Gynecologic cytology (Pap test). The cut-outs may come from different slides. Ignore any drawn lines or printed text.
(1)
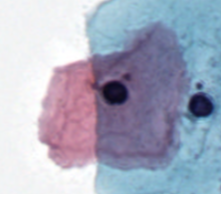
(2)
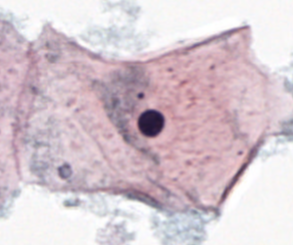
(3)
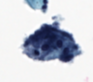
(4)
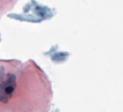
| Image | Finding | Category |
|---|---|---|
| 1 | superficial squamous cell(s) | normal cellular component |
| 2 | superficial squamous cell(s) | normal cellular component |
| 3 | shift in flora suggestive of bacterial vaginosis | organism |
| 4 | Trichomonas vaginalis | organism |